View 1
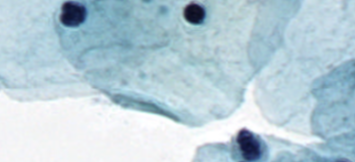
Cervical Pap test under the microscope.
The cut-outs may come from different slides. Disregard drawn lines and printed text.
Finding: superficial squamous cell(s)
Category: normal cellular component
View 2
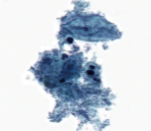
Finding: Gardnerella vaginalis
Category: organism
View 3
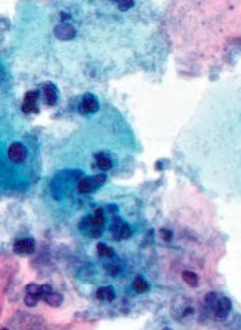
Finding: neutrophil(s)
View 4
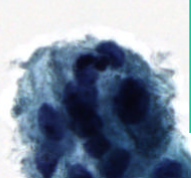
Finding: endocervical glandular cell(s)
Category: normal cellular component
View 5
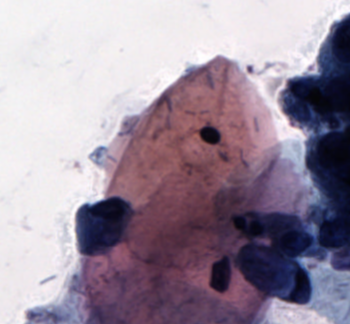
Finding: superficial squamous cell(s)
Category: normal cellular component